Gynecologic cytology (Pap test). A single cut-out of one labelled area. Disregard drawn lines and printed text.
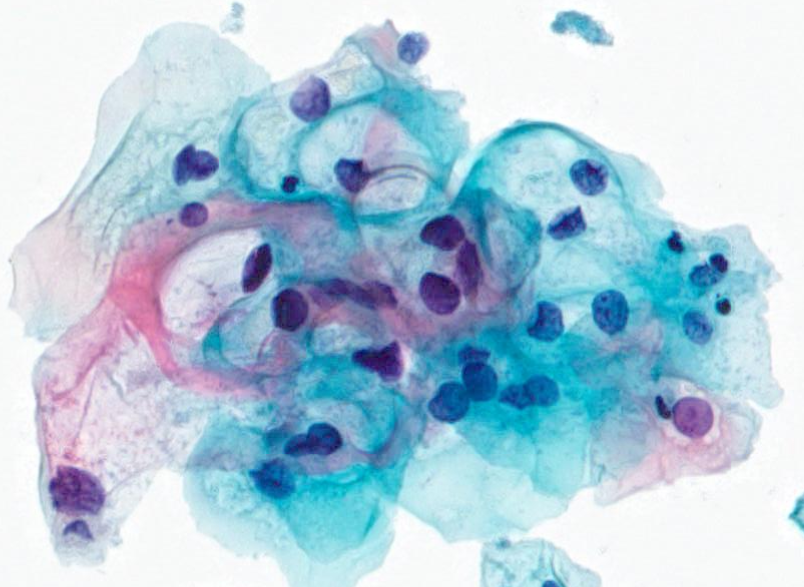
Low-grade squamous intraepithelial lesion (LSIL).